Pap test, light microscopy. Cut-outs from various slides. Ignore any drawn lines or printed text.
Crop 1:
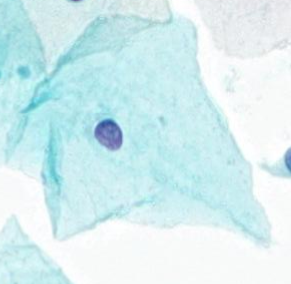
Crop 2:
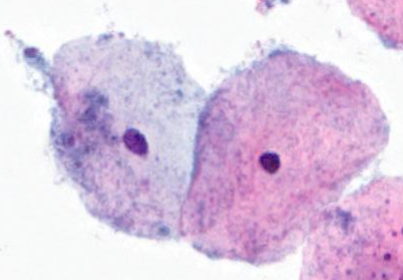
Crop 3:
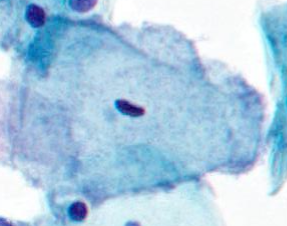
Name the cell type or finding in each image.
Crop 1: intermediate squamous cell(s)
Crop 2: Gardnerella vaginalis
Crop 3: Gardnerella vaginalis